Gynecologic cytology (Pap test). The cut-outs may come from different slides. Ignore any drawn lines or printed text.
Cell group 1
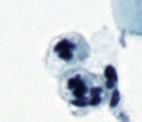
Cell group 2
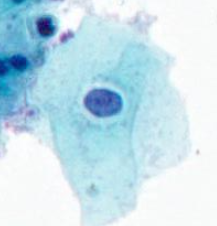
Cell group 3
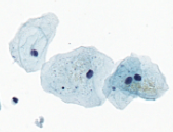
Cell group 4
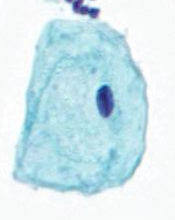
Cell group 1: polymorphonuclear neutrophil(s)
Cell group 2: ASC-US
Cell group 3: intermediate squamous cell(s)
Cell group 4: intermediate squamous cell(s)